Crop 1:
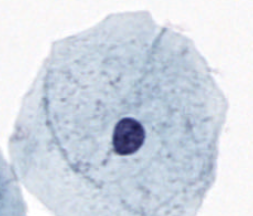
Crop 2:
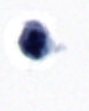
Pap test, light microscopy.
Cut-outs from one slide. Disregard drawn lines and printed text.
Crop 1: intermediate squamous cell(s)
Crop 2: neutrophil(s)